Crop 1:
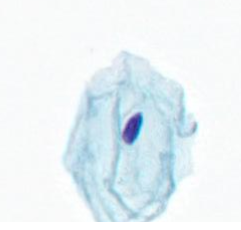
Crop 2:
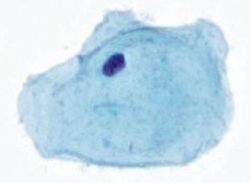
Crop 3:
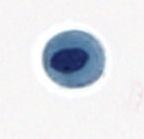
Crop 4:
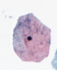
Papanicolaou-stained cervical cytology.
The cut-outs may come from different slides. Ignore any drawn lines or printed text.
{"crop_1": "superficial squamous cell(s)", "crop_2": "superficial squamous cell(s)", "crop_3": "parabasal cell(s)", "crop_4": "superficial squamous cell(s)"}